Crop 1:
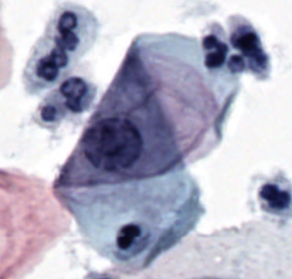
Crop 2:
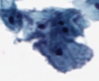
Cervical cytology, Papanicolaou stain.
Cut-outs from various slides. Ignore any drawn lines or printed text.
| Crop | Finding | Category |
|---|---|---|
| 1 | ASC-US | epithelial cell abnormality, squamous |
| 2 | shift in flora suggestive of bacterial vaginosis | organism |